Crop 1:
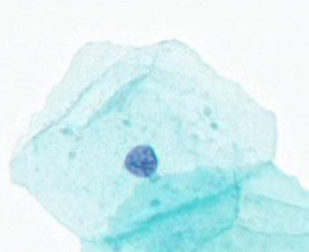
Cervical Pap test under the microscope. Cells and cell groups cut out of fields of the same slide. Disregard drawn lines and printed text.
Seen here: intermediate squamous cell(s) (category: normal cellular component).
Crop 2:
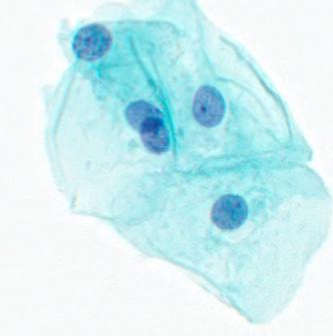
Intermediate squamous cell(s). Category: normal cellular component.
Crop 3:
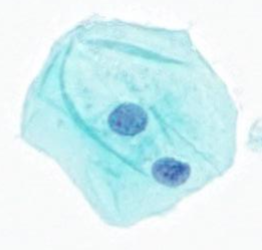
Intermediate squamous cell(s). Category: normal cellular component.